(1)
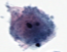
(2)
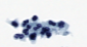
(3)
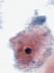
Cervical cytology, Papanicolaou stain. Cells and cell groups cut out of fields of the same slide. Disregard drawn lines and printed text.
Image 1: shift in flora suggestive of bacterial vaginosis
Image 2: neutrophil(s)
Image 3: shift in flora suggestive of bacterial vaginosis